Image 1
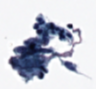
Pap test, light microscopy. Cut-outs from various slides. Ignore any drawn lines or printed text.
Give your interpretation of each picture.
Endocervical cell(s).
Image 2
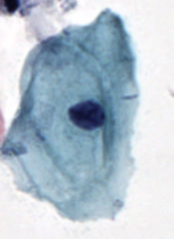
Seen here: intermediate squamous cell(s) (category: normal cellular component).
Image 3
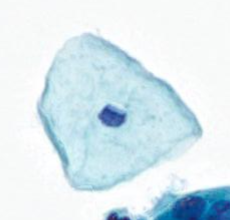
The finding here is intermediate squamous cell(s).
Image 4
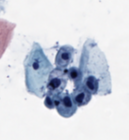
Seen here: atypical squamous cells of undetermined significance (ASC-US) (category: epithelial cell abnormality, squamous).
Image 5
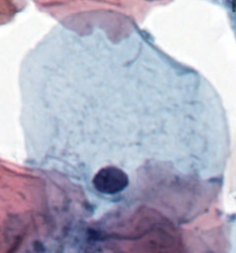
Seen here: intermediate squamous cell(s) (category: normal cellular component).
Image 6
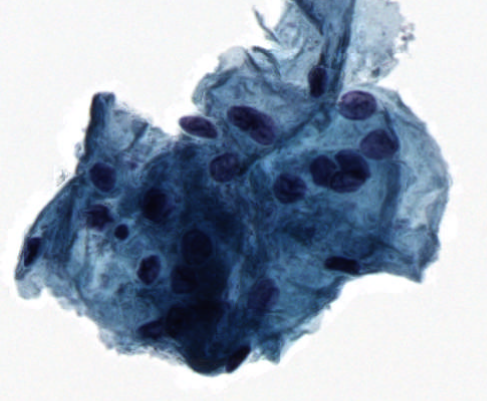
Read as LSIL.